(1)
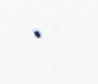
Cervical Pap test under the microscope.
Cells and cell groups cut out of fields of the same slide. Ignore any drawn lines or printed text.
{"finding": "neutrophil(s)"}
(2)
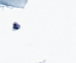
{"finding": "neutrophil(s)"}
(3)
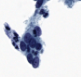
{"finding": "HSIL", "category": "epithelial cell abnormality, squamous"}
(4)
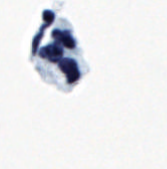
{"finding": "neutrophil(s)"}
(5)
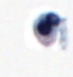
{"finding": "neutrophil(s)"}
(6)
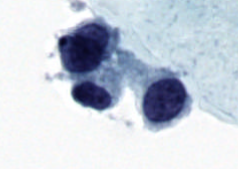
{"finding": "HSIL", "category": "epithelial cell abnormality, squamous"}